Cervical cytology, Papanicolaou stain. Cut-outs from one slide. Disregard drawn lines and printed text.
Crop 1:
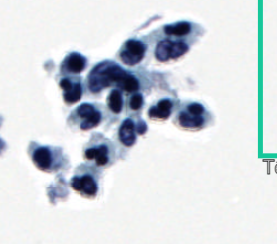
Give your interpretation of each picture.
Read as polymorphonuclear neutrophil(s).
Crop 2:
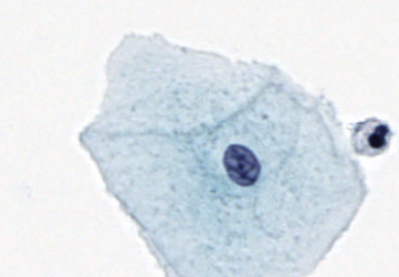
Read as intermediate squamous cell(s).
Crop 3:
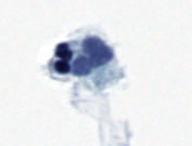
This shows polymorphonuclear neutrophil(s).
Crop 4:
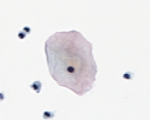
Superficial squamous cell(s).
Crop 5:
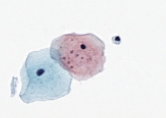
Read as superficial squamous cell(s).